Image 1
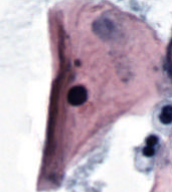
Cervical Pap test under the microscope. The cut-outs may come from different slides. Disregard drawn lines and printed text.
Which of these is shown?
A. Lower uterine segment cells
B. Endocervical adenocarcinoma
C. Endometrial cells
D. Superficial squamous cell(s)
D. Superficial squamous cell(s)
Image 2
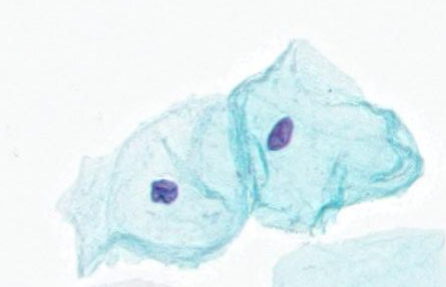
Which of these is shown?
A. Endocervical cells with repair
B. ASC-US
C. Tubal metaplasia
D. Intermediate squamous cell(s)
D. Intermediate squamous cell(s)